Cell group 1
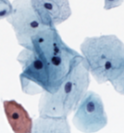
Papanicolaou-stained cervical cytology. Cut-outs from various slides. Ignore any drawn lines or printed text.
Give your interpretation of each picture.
Intermediate squamous cell(s).
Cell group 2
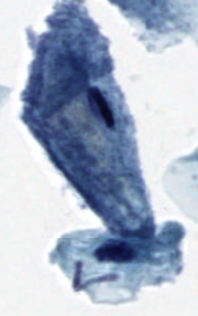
The finding here is Candida spp.
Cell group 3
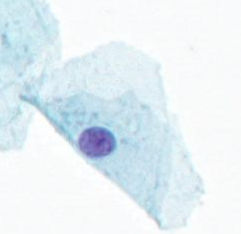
The finding here is intermediate squamous cell(s).
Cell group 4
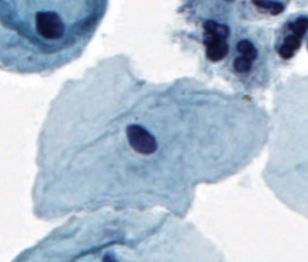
Intermediate squamous cell(s).
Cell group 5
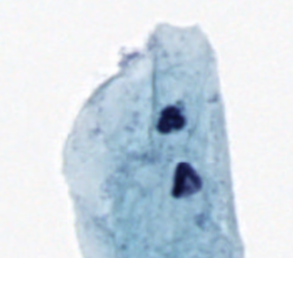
Seen here: superficial squamous cell(s) (category: normal cellular component).